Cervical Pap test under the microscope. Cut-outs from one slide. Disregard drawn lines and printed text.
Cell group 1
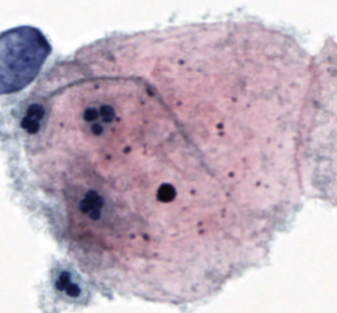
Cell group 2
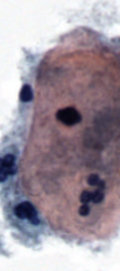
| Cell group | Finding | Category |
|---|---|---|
| 1 | superficial squamous cell(s) | normal cellular component |
| 2 | superficial squamous cell(s) | normal cellular component |